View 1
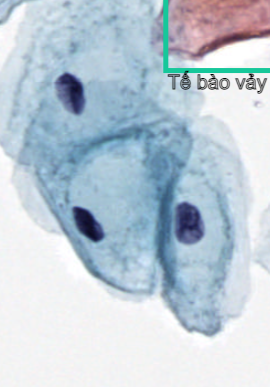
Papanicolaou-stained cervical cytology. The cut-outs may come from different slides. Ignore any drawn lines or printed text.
Intermediate squamous cell(s). Category: normal cellular component.
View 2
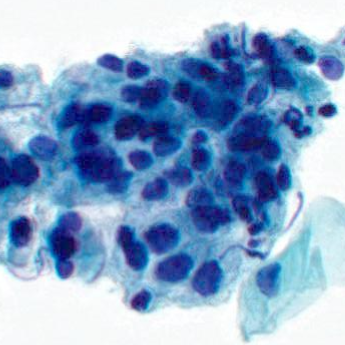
The finding here is atypical endocervical cells, favor neoplastic.
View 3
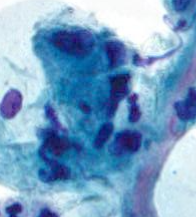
This shows endocervical glandular cell(s).
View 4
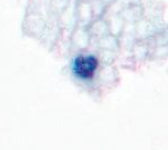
Read as polymorphonuclear neutrophil(s).
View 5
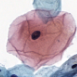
Seen here: superficial squamous cell(s) (category: normal cellular component).